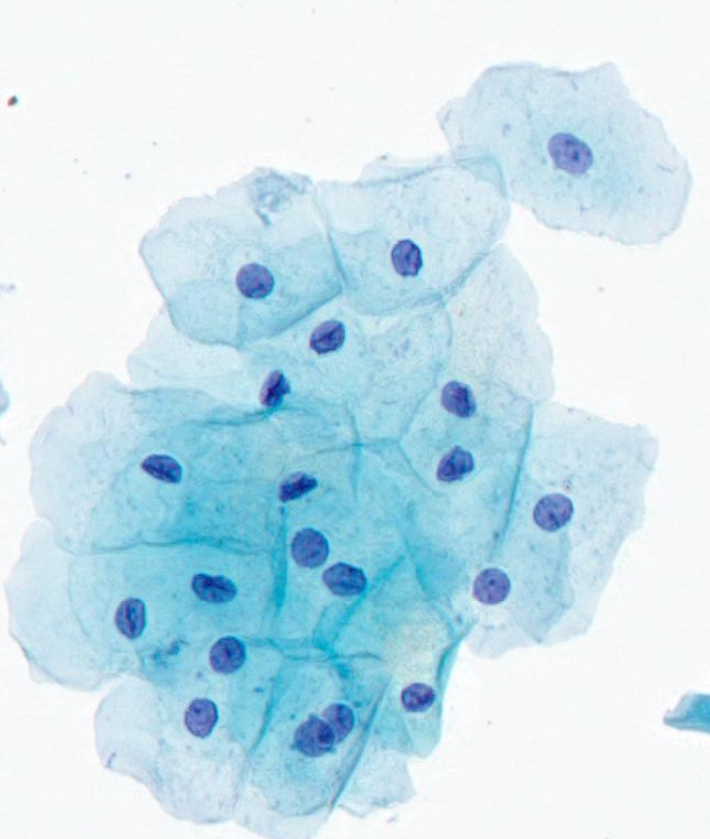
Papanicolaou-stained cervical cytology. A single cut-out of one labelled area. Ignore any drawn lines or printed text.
{"finding": "intermediate squamous cell(s)", "category": "normal cellular component"}